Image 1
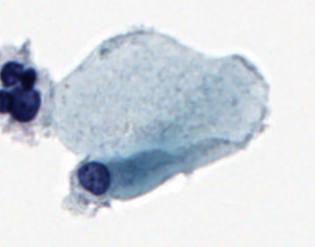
Cervical Pap test under the microscope.
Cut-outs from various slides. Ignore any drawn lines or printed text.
Finding: intermediate squamous cell(s)
Category: normal cellular component
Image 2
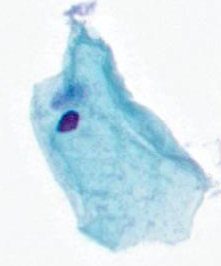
Finding: superficial squamous cell(s)
Category: normal cellular component
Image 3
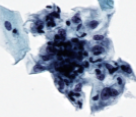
Finding: neutrophil(s)
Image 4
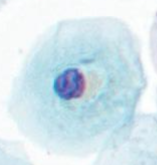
Finding: intermediate squamous cell(s)
Category: normal cellular component
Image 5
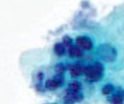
Finding: neutrophil(s)
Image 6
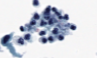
Finding: neutrophil(s)
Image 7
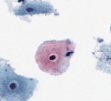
Finding: squamous cell(s) with a perinuclear halo
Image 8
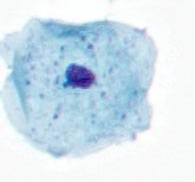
Finding: intermediate squamous cell(s)
Category: normal cellular component